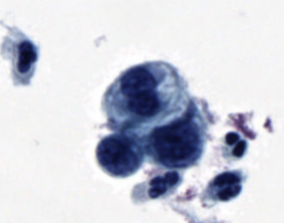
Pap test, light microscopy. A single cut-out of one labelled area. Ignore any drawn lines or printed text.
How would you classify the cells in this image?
The finding here is ASC-H.